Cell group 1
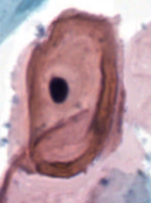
Papanicolaou-stained cervical cytology.
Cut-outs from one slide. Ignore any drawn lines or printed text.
Finding: superficial squamous cell(s)
Category: normal cellular component
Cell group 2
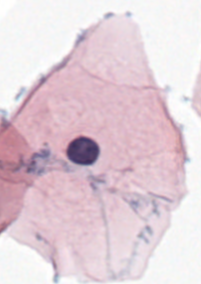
Finding: superficial squamous cell(s)
Category: normal cellular component
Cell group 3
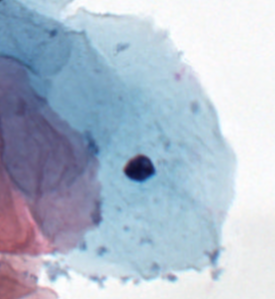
Finding: intermediate squamous cell(s)
Category: normal cellular component